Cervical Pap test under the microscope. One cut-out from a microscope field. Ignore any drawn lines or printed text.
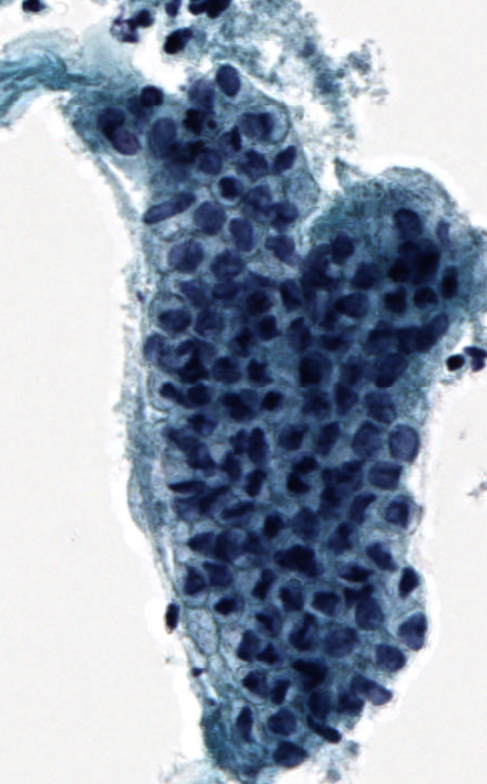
Endocervical glandular cell(s). Category: normal cellular component.